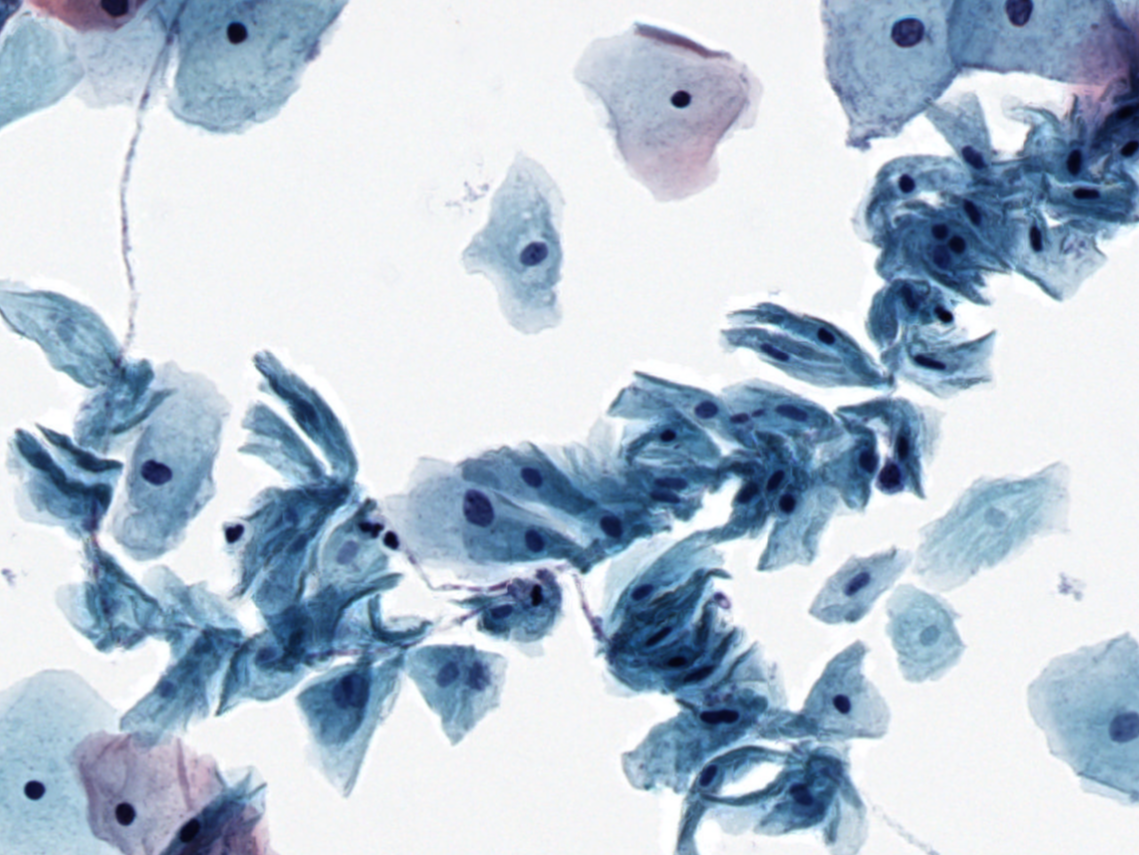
Pap test, light microscopy.
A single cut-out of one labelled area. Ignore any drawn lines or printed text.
{"finding": "Candida spp.", "category": "organism"}